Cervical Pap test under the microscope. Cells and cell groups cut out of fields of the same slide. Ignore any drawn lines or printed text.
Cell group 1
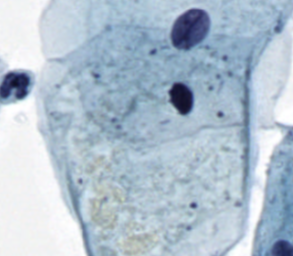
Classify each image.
The finding here is superficial squamous cell(s).
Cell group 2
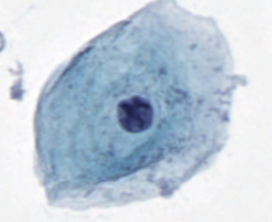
Intermediate squamous cell(s). Category: normal cellular component.
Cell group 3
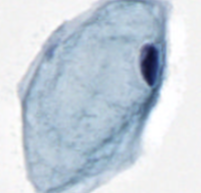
This shows superficial squamous cell(s).
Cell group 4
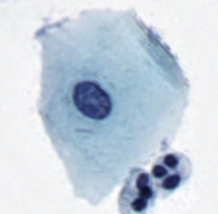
Intermediate squamous cell(s). Category: normal cellular component.